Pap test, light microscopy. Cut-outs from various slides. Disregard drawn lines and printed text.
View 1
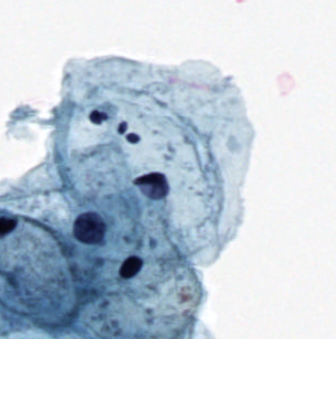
{"finding": "intermediate squamous cell(s)", "category": "normal cellular component"}
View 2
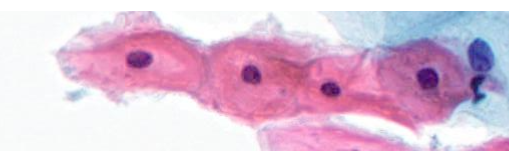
{"finding": "superficial squamous cell(s)", "category": "normal cellular component"}
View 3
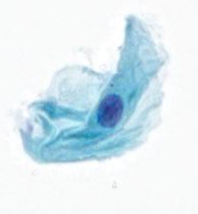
{"finding": "intermediate squamous cell(s)", "category": "normal cellular component"}
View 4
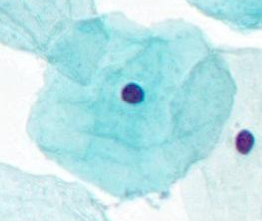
{"finding": "superficial squamous cell(s)", "category": "normal cellular component"}
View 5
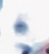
{"finding": "Trichomonas vaginalis", "category": "organism"}
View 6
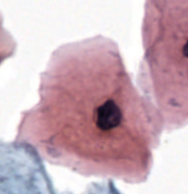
{"finding": "superficial squamous cell(s)", "category": "normal cellular component"}